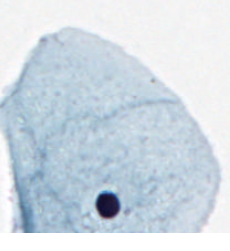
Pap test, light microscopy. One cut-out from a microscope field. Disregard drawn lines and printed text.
{"finding": "intermediate squamous cell(s)", "category": "normal cellular component"}